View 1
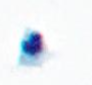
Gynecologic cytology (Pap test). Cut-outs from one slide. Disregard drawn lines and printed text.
Read as polymorphonuclear neutrophil(s).
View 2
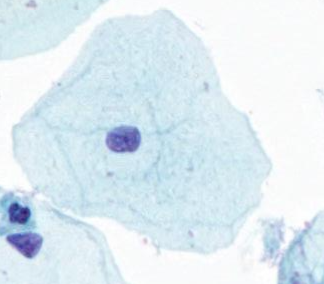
The finding here is intermediate squamous cell(s).
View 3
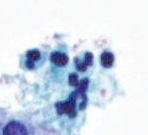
Read as polymorphonuclear neutrophil(s).
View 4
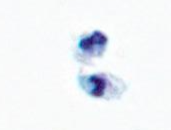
The finding here is polymorphonuclear neutrophil(s).
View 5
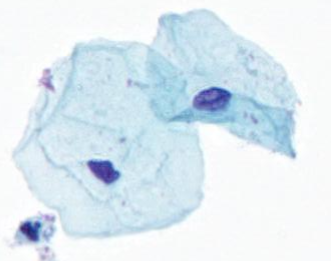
Read as intermediate squamous cell(s).
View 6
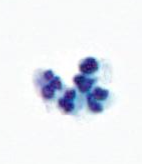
Polymorphonuclear neutrophil(s).